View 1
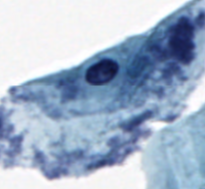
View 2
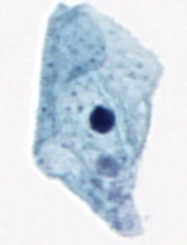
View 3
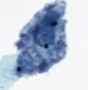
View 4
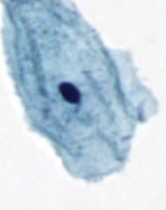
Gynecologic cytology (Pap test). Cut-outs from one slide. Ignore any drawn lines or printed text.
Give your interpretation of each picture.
View 1: superficial squamous cell(s)
View 2: superficial squamous cell(s)
View 3: Gardnerella vaginalis (shift in flora suggestive of bacterial vaginosis)
View 4: superficial squamous cell(s)